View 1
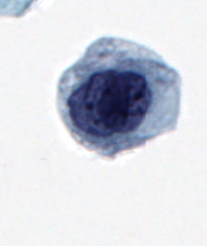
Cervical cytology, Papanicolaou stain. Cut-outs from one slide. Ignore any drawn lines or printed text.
ASC-H.
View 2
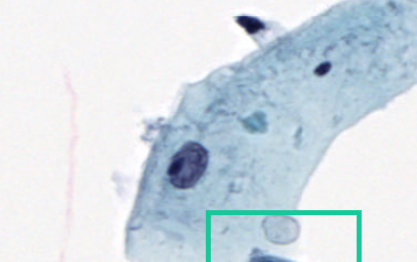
Interpretation: intermediate squamous cell(s).